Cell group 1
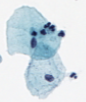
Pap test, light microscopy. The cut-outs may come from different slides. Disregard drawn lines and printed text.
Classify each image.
This shows intermediate squamous cell(s).
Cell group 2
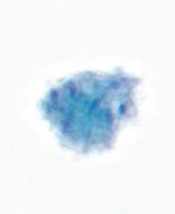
The finding here is Trichomonas vaginalis.
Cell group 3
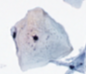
Seen here: superficial squamous cell(s) (category: normal cellular component).